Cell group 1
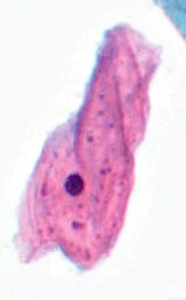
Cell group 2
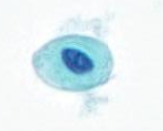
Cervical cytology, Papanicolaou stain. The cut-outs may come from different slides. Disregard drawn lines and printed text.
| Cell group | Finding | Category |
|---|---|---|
| 1 | superficial squamous cell(s) | normal cellular component |
| 2 | atypical squamous cells of undetermined significance (ASC-US) | epithelial cell abnormality, squamous |